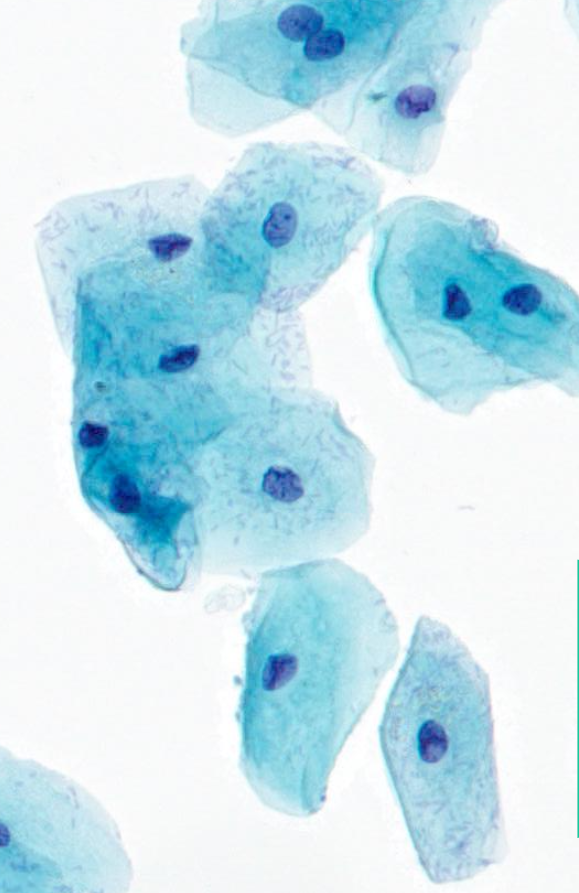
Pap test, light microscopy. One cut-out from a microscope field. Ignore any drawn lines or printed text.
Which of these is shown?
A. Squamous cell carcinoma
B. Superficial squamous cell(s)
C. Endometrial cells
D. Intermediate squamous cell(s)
D. Intermediate squamous cell(s)